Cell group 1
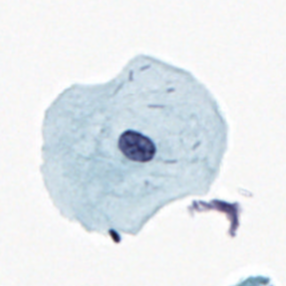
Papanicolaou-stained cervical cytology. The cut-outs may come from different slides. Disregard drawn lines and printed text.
Interpretation: intermediate squamous cell(s).
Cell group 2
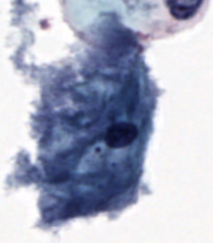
Seen here: shift in flora suggestive of bacterial vaginosis (category: organism).
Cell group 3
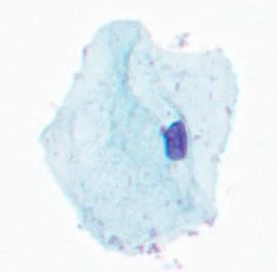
The finding here is intermediate squamous cell(s).
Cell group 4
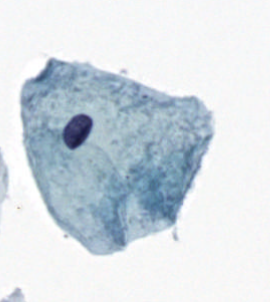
Seen here: intermediate squamous cell(s) (category: normal cellular component).
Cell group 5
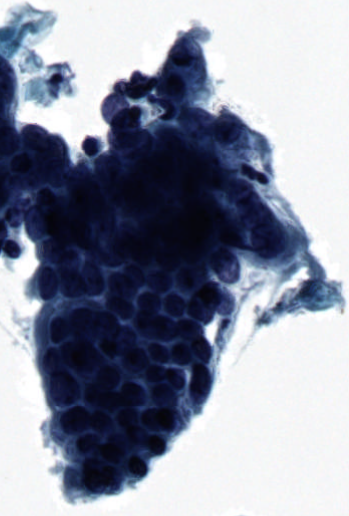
Endocervical glandular cell(s).
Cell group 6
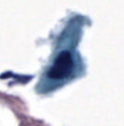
The finding here is squamous metaplasia.
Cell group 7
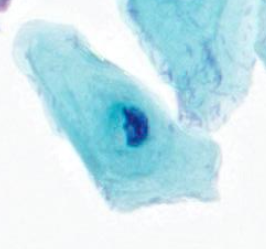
Superficial squamous cell(s). Category: normal cellular component.
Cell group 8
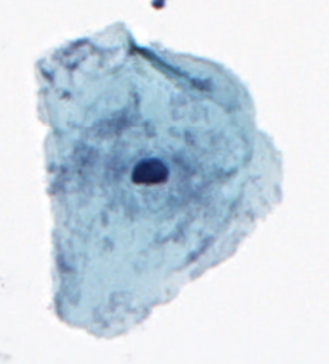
Seen here: shift in flora suggestive of bacterial vaginosis (category: organism).